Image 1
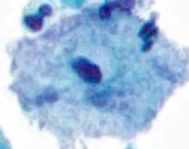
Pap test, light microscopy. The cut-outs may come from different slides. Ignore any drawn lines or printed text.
Read as Gardnerella vaginalis (shift in flora suggestive of bacterial vaginosis).
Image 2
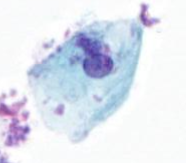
The finding here is intermediate squamous cell(s).
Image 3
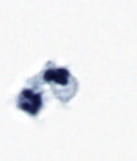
Interpretation: polymorphonuclear neutrophil(s).
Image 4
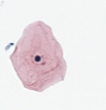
Superficial squamous cell(s).